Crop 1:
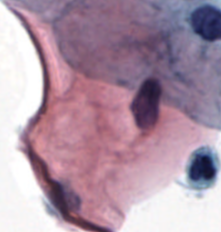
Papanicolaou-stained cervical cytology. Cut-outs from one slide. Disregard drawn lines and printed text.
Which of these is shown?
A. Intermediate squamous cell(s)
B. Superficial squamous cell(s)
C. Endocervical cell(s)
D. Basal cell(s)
B. Superficial squamous cell(s)
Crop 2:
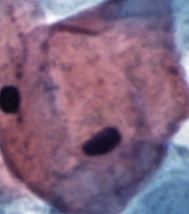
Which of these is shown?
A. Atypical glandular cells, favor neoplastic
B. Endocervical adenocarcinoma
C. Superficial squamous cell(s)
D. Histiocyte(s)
C. Superficial squamous cell(s)
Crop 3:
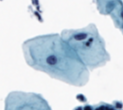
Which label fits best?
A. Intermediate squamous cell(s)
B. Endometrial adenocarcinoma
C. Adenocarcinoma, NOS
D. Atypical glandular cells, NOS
A. Intermediate squamous cell(s)